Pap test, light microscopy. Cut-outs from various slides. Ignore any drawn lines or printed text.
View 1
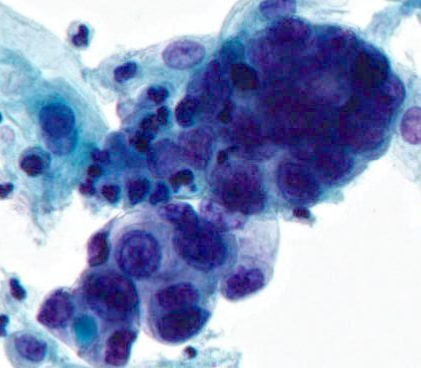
{"finding": "HSIL", "category": "epithelial cell abnormality, squamous"}
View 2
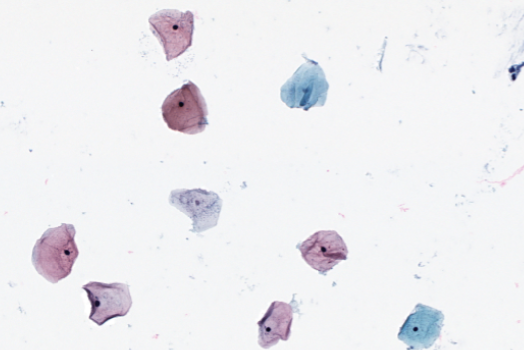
{"finding": "superficial squamous cell(s)", "category": "normal cellular component"}